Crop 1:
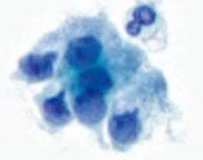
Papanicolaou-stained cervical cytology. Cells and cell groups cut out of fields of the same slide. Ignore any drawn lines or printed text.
{"finding": "squamous metaplasia", "category": "non-neoplastic finding"}
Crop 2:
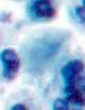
{"finding": "Trichomonas vaginalis", "category": "organism"}
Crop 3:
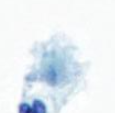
{"finding": "Trichomonas vaginalis", "category": "organism"}